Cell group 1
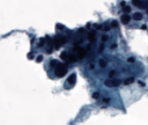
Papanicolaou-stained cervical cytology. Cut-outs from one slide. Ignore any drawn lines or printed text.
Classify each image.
Seen here: adenocarcinoma in situ (AIS) (category: epithelial cell abnormality, glandular).
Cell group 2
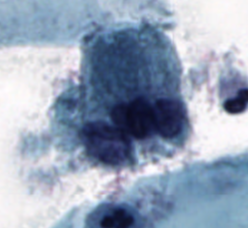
Endocervical cell(s). Category: normal cellular component.
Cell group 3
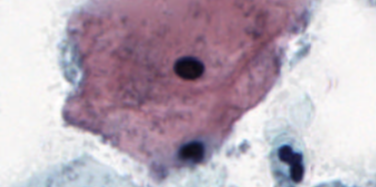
The finding here is superficial squamous cell(s).
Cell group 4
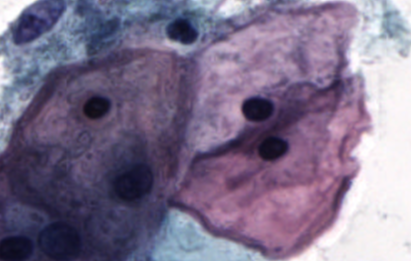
The finding here is superficial squamous cell(s).
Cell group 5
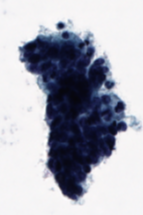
Interpretation: adenocarcinoma in situ (AIS).